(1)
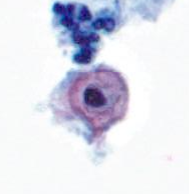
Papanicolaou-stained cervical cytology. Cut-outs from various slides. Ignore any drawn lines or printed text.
Finding: ASC-US
Category: epithelial cell abnormality, squamous
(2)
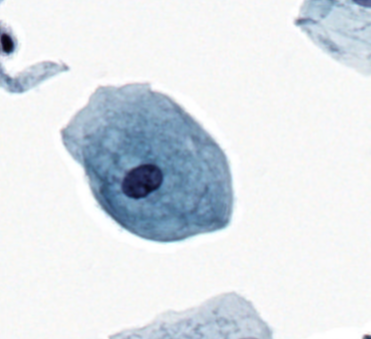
Finding: intermediate squamous cell(s)
Category: normal cellular component
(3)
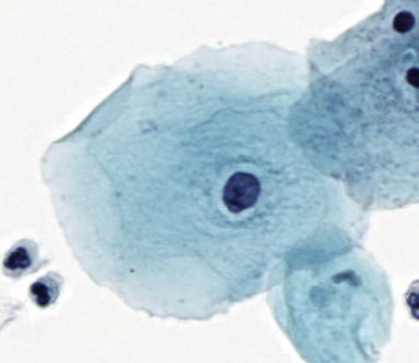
Finding: intermediate squamous cell(s)
Category: normal cellular component
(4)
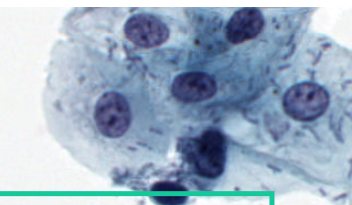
Finding: intermediate squamous cell(s)
Category: normal cellular component
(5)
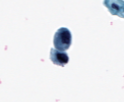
Finding: high-grade squamous intraepithelial lesion (HSIL)
Category: epithelial cell abnormality, squamous
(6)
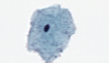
Finding: superficial squamous cell(s)
Category: normal cellular component
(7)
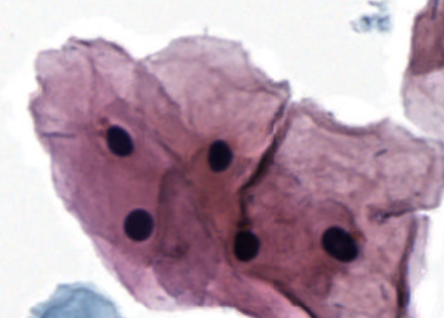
Finding: superficial squamous cell(s)
Category: normal cellular component
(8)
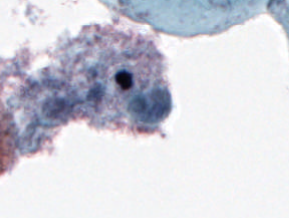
Finding: Trichomonas vaginalis
Category: organism